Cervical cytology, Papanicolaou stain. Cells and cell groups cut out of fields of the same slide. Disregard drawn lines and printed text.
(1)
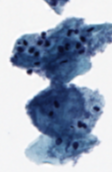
The finding here is Gardnerella vaginalis.
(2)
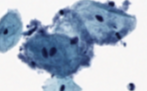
Interpretation: Gardnerella vaginalis.
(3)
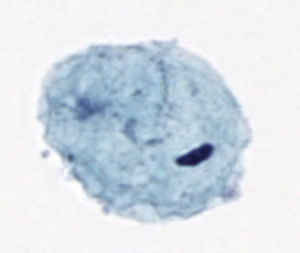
Superficial squamous cell(s).
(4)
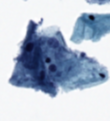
Gardnerella vaginalis. Category: organism.
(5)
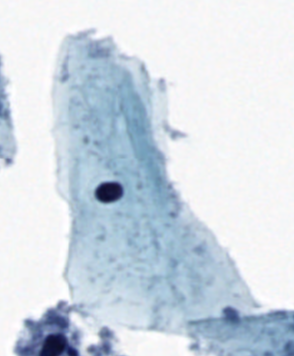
Seen here: superficial squamous cell(s) (category: normal cellular component).
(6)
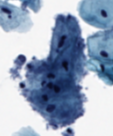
Gardnerella vaginalis.